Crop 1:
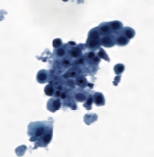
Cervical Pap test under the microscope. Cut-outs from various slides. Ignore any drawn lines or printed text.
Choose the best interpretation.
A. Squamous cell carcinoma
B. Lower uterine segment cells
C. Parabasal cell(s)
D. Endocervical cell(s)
C. Parabasal cell(s)
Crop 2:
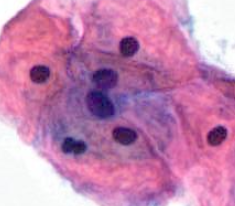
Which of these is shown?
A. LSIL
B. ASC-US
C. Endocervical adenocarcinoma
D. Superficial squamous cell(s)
D. Superficial squamous cell(s)